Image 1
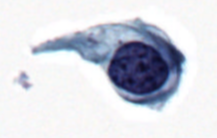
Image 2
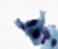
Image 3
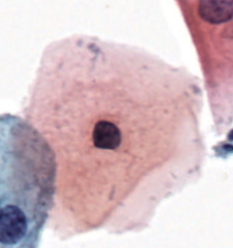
Cervical cytology, Papanicolaou stain.
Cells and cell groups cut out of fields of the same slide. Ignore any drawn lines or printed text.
Image 1: HSIL
Image 2: endocervical glandular cell(s)
Image 3: superficial squamous cell(s)